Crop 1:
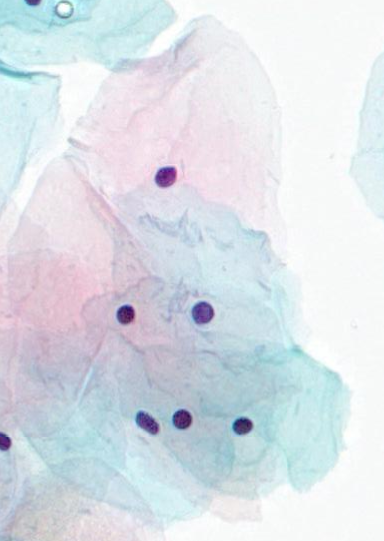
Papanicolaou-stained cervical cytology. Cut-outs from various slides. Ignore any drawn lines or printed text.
{"finding": "superficial squamous cell(s)", "category": "normal cellular component"}
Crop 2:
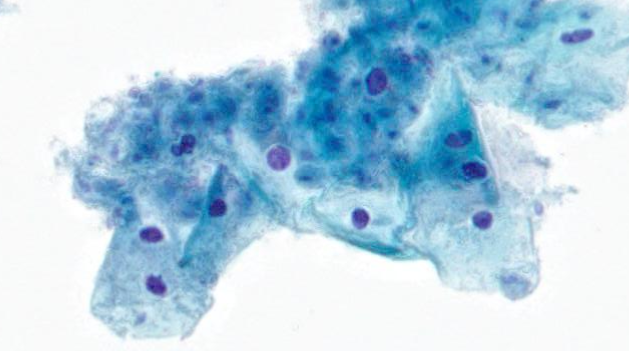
{"finding": "Trichomonas vaginalis", "category": "organism"}
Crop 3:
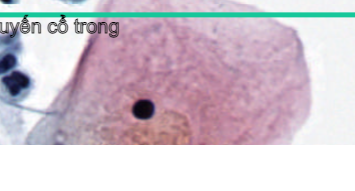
{"finding": "superficial squamous cell(s)", "category": "normal cellular component"}
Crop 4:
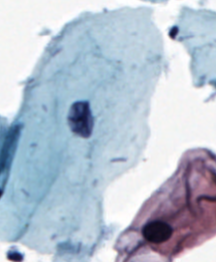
{"finding": "intermediate squamous cell(s)", "category": "normal cellular component"}
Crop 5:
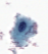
{"finding": "squamous metaplasia", "category": "non-neoplastic finding"}